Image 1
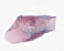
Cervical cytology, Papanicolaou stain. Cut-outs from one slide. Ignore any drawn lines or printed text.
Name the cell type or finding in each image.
Seen here: superficial squamous cell(s) (category: normal cellular component).
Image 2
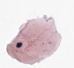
Superficial squamous cell(s).
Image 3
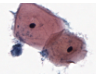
Superficial squamous cell(s). Category: normal cellular component.
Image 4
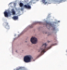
The finding here is superficial squamous cell(s).